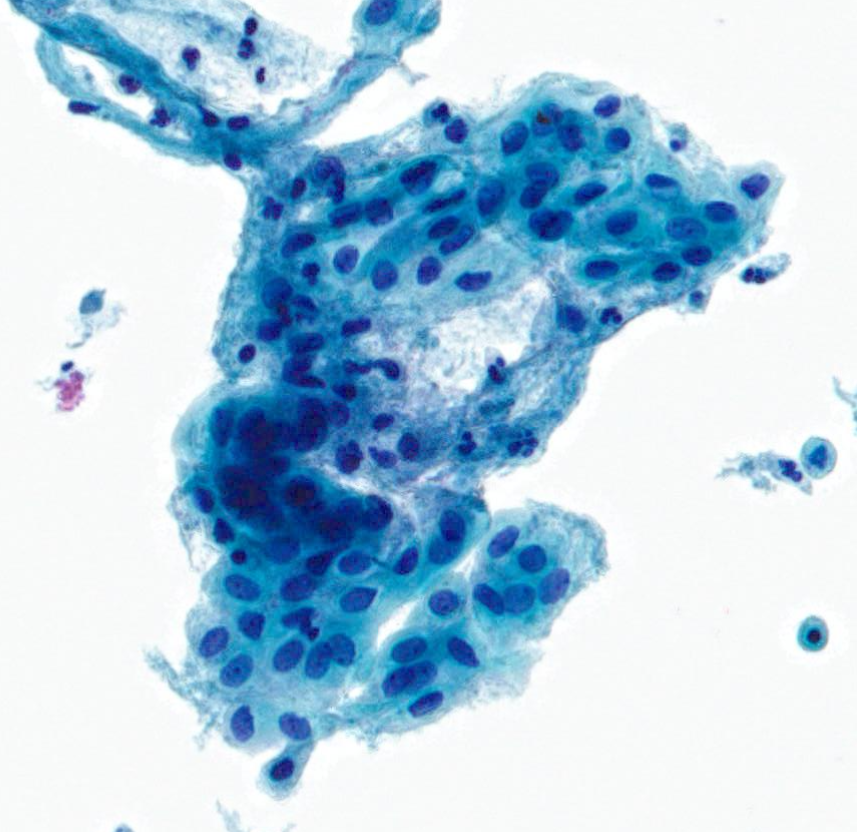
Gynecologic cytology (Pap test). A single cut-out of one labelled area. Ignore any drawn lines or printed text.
Read as parabasal cell(s).